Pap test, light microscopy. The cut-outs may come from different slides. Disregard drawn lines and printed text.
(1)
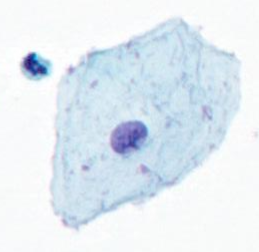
Finding: intermediate squamous cell(s)
Category: normal cellular component
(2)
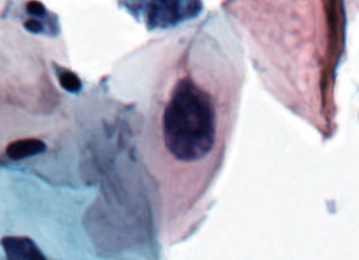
Finding: low-grade squamous intraepithelial lesion (LSIL)
Category: epithelial cell abnormality, squamous
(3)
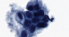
Finding: endocervical cell(s)
Category: normal cellular component
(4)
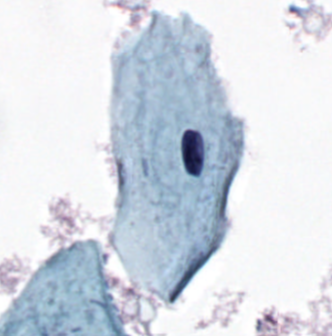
Finding: intermediate squamous cell(s)
Category: normal cellular component